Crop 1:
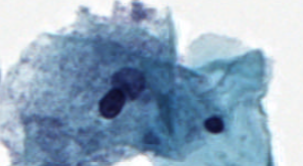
Gynecologic cytology (Pap test).
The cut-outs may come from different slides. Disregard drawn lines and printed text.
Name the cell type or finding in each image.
Read as superficial squamous cell(s).
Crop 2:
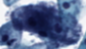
Gardnerella vaginalis.
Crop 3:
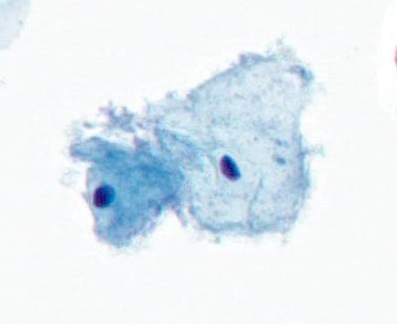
The finding here is Gardnerella vaginalis.
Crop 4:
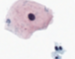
Read as superficial squamous cell(s).
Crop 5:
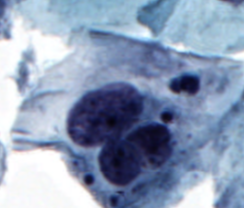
Seen here: high-grade squamous intraepithelial lesion (HSIL) (category: epithelial cell abnormality, squamous).